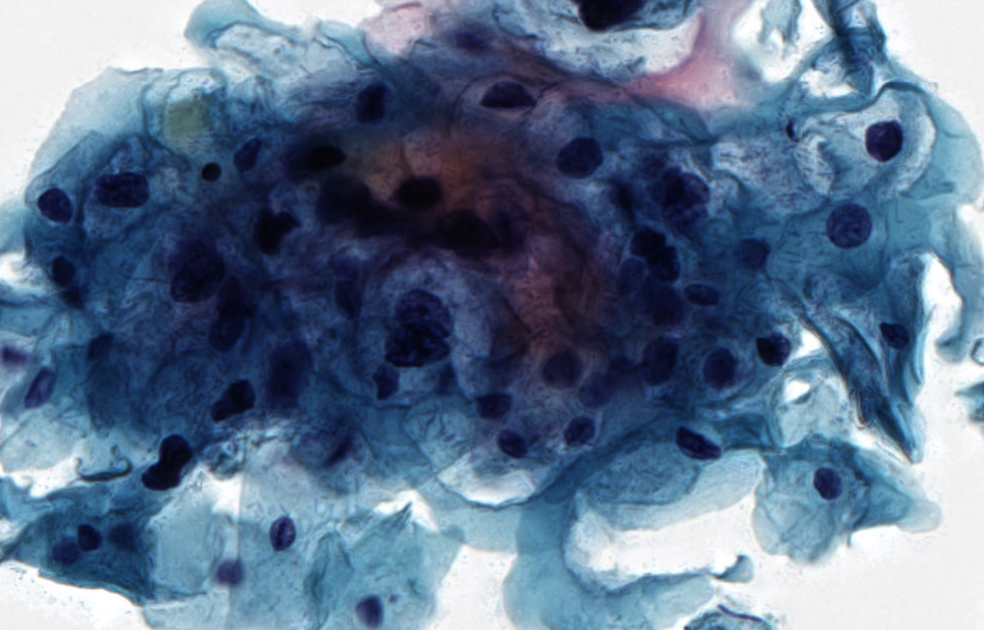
Cervical Pap test under the microscope.
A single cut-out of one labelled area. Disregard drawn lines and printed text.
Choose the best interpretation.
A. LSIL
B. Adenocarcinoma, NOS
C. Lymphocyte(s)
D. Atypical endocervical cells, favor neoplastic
A. LSIL